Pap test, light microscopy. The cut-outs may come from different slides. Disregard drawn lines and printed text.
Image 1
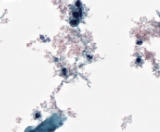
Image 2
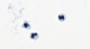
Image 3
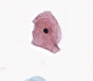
Image 1: Candida spp.
Image 2: neutrophil(s)
Image 3: superficial squamous cell(s)